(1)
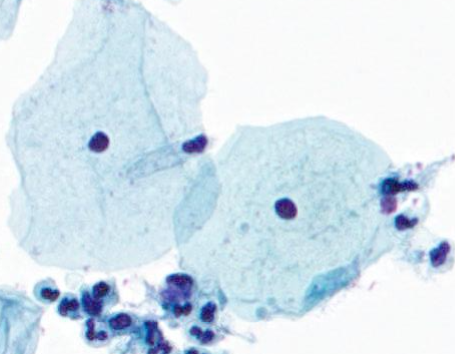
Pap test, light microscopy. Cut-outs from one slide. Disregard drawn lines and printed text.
Seen here: superficial squamous cell(s) (category: normal cellular component).
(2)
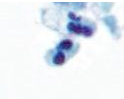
Interpretation: polymorphonuclear neutrophil(s).
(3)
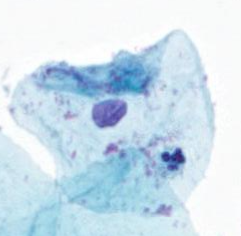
Read as intermediate squamous cell(s).
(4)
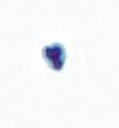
Polymorphonuclear neutrophil(s).
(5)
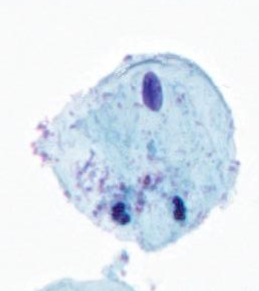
Intermediate squamous cell(s). Category: normal cellular component.